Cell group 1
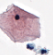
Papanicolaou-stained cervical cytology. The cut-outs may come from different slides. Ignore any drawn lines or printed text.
Read as superficial squamous cell(s).
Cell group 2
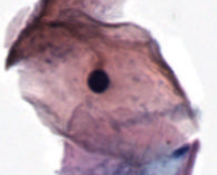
Interpretation: superficial squamous cell(s).